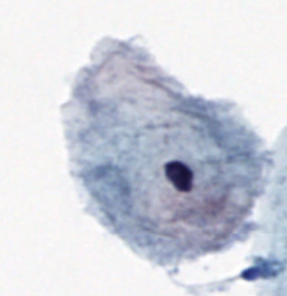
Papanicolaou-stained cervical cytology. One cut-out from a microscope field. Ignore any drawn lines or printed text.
Superficial squamous cell(s). Category: normal cellular component.